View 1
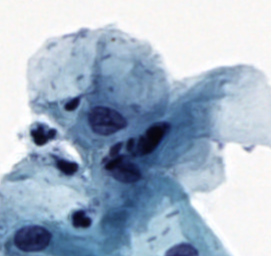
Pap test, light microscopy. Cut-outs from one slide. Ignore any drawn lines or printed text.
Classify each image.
Intermediate squamous cell(s).
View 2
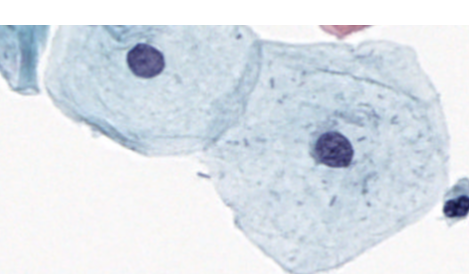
Intermediate squamous cell(s).
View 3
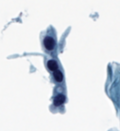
The finding here is ASC-H.
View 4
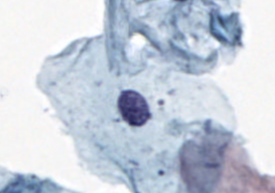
Read as intermediate squamous cell(s).
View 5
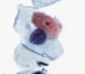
Seen here: LSIL (category: epithelial cell abnormality, squamous).